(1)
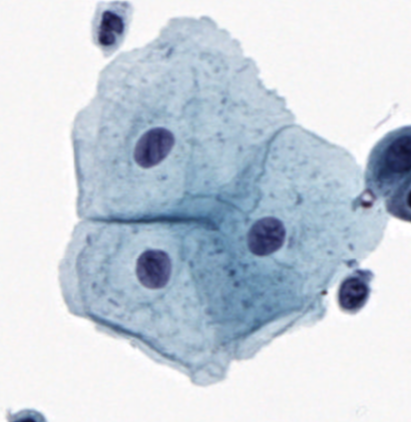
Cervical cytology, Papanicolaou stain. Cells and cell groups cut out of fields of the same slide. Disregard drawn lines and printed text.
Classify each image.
Interpretation: intermediate squamous cell(s).
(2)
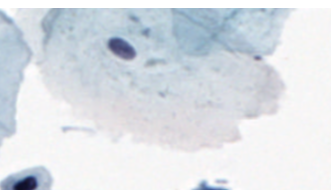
Read as superficial squamous cell(s).
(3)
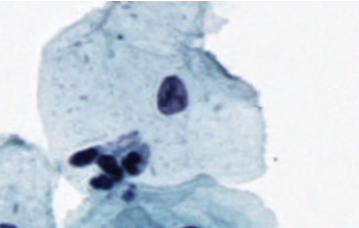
Read as intermediate squamous cell(s).
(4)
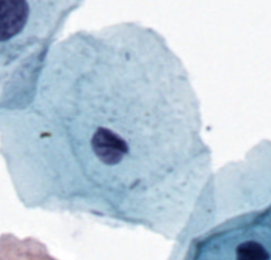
Interpretation: intermediate squamous cell(s).